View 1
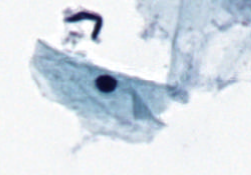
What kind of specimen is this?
Pap test, light microscopy.
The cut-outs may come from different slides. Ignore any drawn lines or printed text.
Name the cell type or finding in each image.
Seen here: superficial squamous cell(s) (category: normal cellular component).
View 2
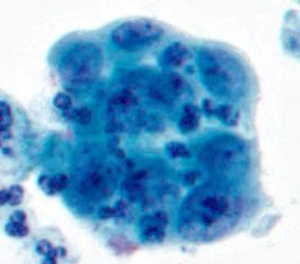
Squamous metaplasia.
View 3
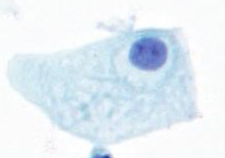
Intermediate squamous cell(s).
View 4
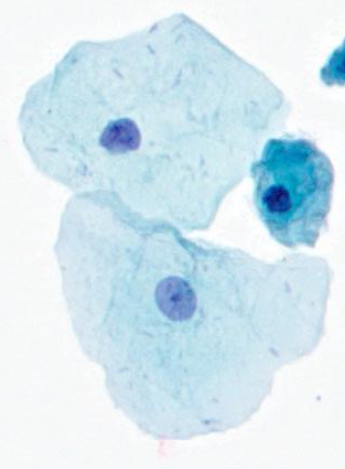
Intermediate squamous cell(s). Category: normal cellular component.
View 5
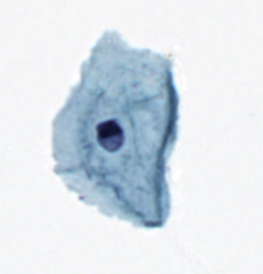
Read as intermediate squamous cell(s).
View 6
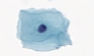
Seen here: intermediate squamous cell(s) (category: normal cellular component).
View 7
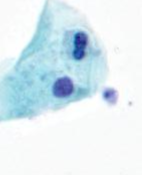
Intermediate squamous cell(s). Category: normal cellular component.
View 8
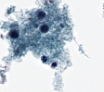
Gardnerella vaginalis. Category: organism.